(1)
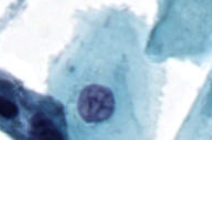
Cervical cytology, Papanicolaou stain.
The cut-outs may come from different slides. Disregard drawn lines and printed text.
{"finding": "intermediate squamous cell(s)", "category": "normal cellular component"}
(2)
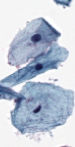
{"finding": "intermediate squamous cell(s)", "category": "normal cellular component"}